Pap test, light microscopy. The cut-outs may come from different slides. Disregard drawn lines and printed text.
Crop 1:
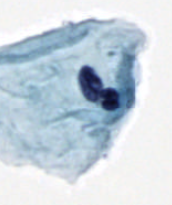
{"finding": "superficial squamous cell(s)", "category": "normal cellular component"}
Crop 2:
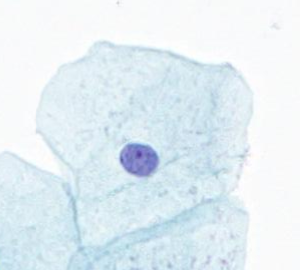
{"finding": "intermediate squamous cell(s)", "category": "normal cellular component"}
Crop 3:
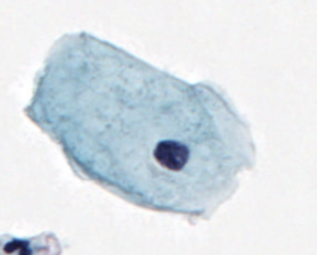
{"finding": "intermediate squamous cell(s)", "category": "normal cellular component"}
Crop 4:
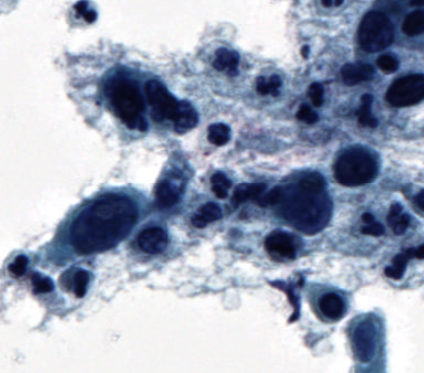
{"finding": "ASC-H", "category": "epithelial cell abnormality, squamous"}